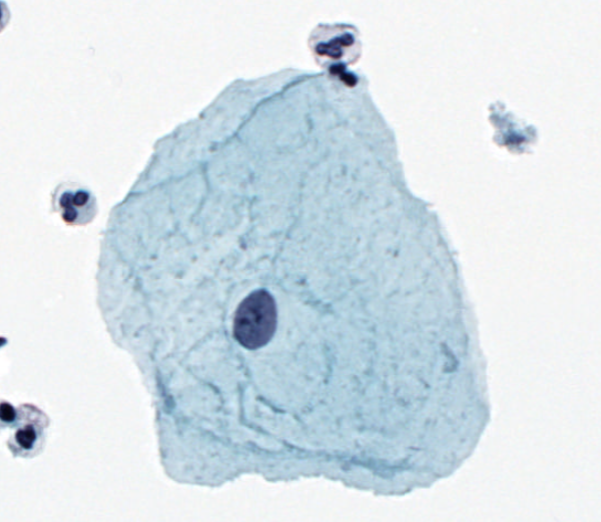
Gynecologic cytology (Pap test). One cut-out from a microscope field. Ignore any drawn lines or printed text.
Finding: intermediate squamous cell(s)
Category: normal cellular component